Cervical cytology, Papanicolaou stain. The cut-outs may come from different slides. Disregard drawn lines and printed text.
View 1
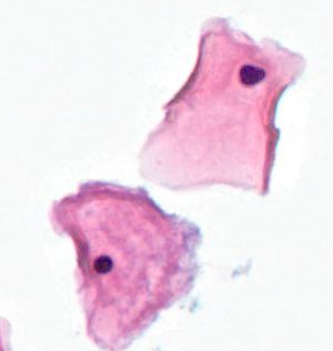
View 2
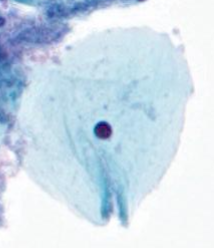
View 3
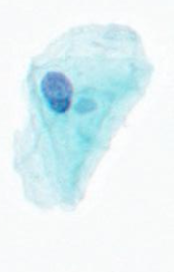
{"view_1": "superficial squamous cell(s)", "view_2": "superficial squamous cell(s)", "view_3": "intermediate squamous cell(s)"}